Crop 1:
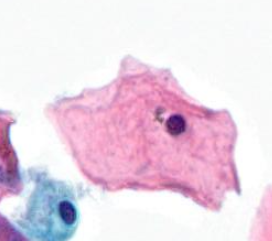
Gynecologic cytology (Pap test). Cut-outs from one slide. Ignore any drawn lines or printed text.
Seen here: superficial squamous cell(s) (category: normal cellular component).
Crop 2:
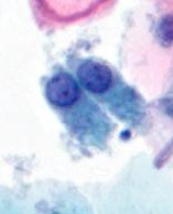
Interpretation: endocervical glandular cell(s).
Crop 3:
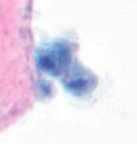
This shows Trichomonas vaginalis.
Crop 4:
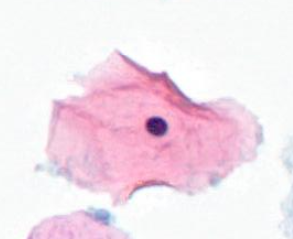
Superficial squamous cell(s).
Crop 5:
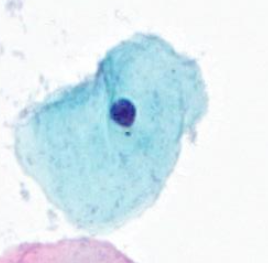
Intermediate squamous cell(s). Category: normal cellular component.
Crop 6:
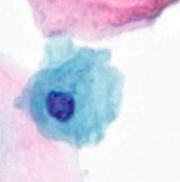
Read as intermediate squamous cell(s).
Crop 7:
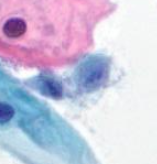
The finding here is Trichomonas vaginalis.
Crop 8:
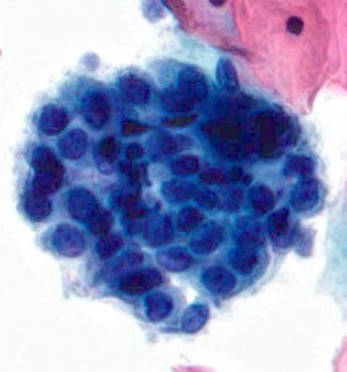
Seen here: endocervical glandular cell(s) (category: normal cellular component).